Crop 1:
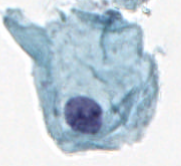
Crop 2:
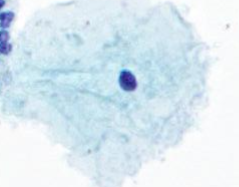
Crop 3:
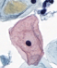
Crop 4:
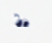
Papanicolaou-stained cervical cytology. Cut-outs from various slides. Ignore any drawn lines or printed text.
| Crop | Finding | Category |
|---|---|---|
| 1 | intermediate squamous cell(s) | normal cellular component |
| 2 | superficial squamous cell(s) | normal cellular component |
| 3 | superficial squamous cell(s) | normal cellular component |
| 4 | neutrophil(s) | - |